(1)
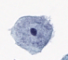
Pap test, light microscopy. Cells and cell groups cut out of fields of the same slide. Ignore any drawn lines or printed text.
Interpretation: Gardnerella vaginalis (shift in flora suggestive of bacterial vaginosis).
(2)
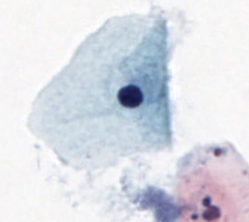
The finding here is superficial squamous cell(s).
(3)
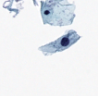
The finding here is intermediate squamous cell(s).
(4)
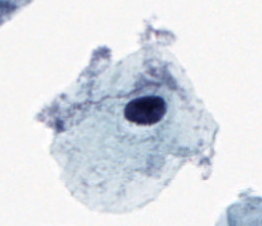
Intermediate squamous cell(s).
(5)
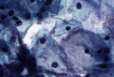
Read as Gardnerella vaginalis (shift in flora suggestive of bacterial vaginosis).
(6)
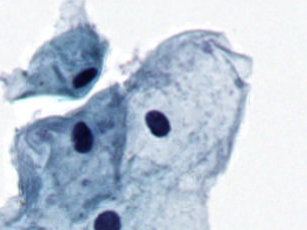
Intermediate squamous cell(s).